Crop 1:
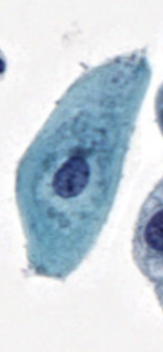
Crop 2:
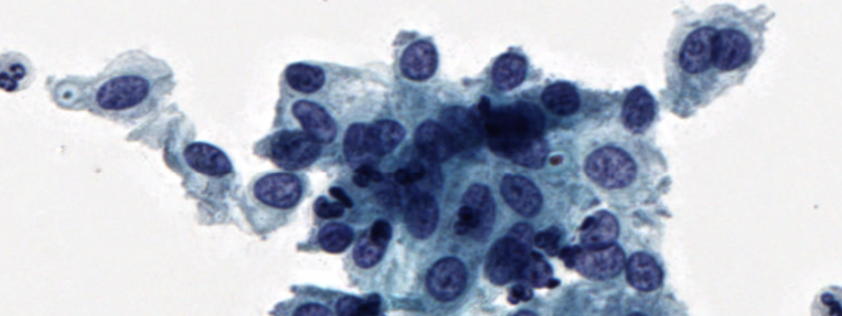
Pap test, light microscopy.
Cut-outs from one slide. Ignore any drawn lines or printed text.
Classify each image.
Crop 1: squamous metaplasia
Crop 2: ASC-H